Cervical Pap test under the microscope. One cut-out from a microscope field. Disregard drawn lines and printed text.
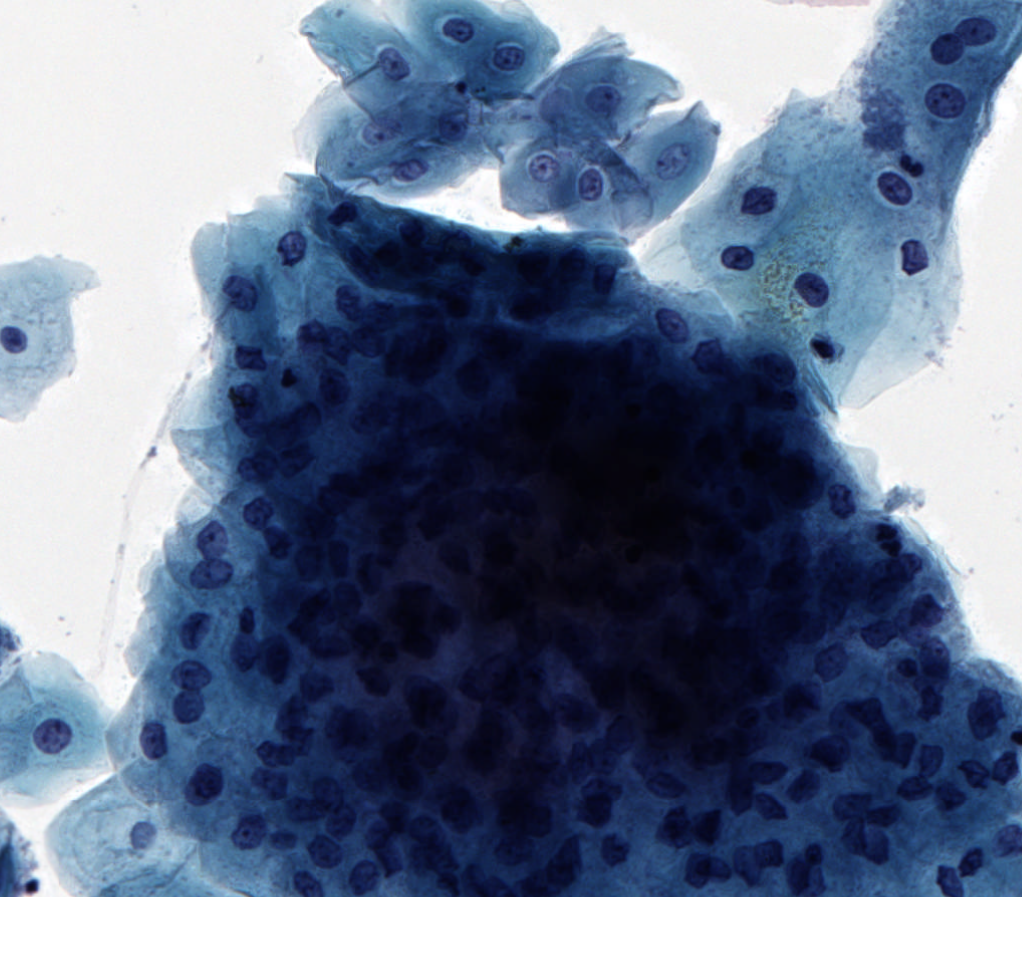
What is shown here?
Seen here: Candida spp. (category: organism).